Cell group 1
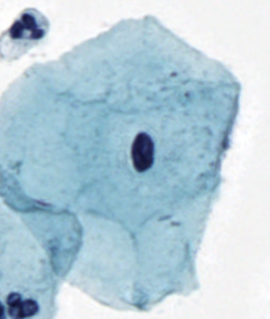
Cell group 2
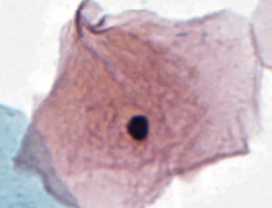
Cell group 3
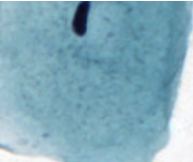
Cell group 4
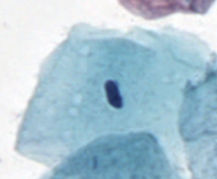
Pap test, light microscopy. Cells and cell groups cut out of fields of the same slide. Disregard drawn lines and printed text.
{"cell_group_1": "superficial squamous cell(s)", "cell_group_2": "superficial squamous cell(s)", "cell_group_3": "superficial squamous cell(s)", "cell_group_4": "superficial squamous cell(s)"}